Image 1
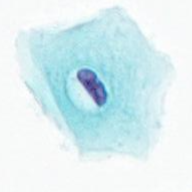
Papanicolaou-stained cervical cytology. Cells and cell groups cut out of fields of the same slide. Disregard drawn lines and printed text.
Intermediate squamous cell(s).
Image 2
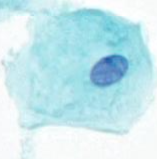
Interpretation: intermediate squamous cell(s).